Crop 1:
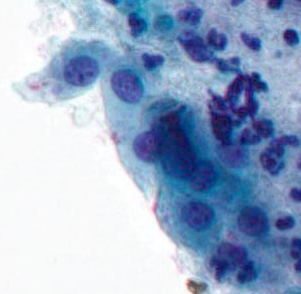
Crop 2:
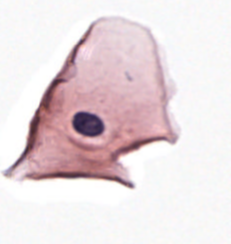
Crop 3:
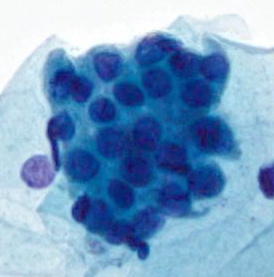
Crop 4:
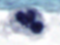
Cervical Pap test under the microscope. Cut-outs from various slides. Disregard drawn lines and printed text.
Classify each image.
Crop 1: squamous metaplasia
Crop 2: intermediate squamous cell(s)
Crop 3: endocervical glandular cell(s)
Crop 4: polymorphonuclear neutrophil(s)